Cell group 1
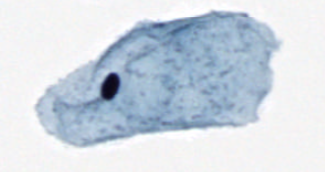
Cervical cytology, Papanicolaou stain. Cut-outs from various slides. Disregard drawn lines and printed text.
Finding: superficial squamous cell(s)
Category: normal cellular component
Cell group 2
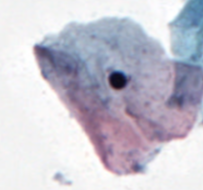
Finding: superficial squamous cell(s)
Category: normal cellular component
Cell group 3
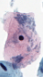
Finding: superficial squamous cell(s)
Category: normal cellular component
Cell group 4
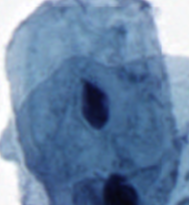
Finding: superficial squamous cell(s)
Category: normal cellular component
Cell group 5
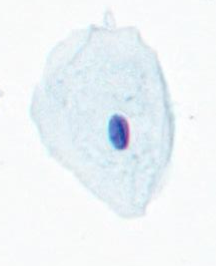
Finding: intermediate squamous cell(s)
Category: normal cellular component
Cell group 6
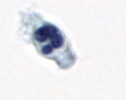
Finding: neutrophil(s)